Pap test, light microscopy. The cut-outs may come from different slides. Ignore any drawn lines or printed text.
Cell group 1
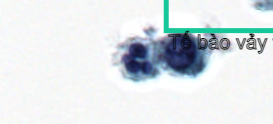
{"finding": "neutrophil(s)"}
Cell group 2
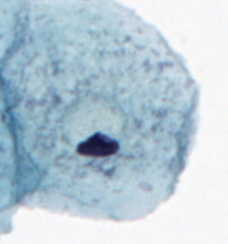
{"finding": "superficial squamous cell(s)", "category": "normal cellular component"}
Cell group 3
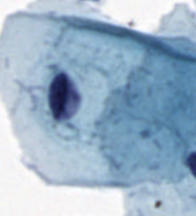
{"finding": "superficial squamous cell(s)", "category": "normal cellular component"}
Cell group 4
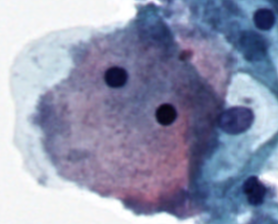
{"finding": "Gardnerella vaginalis", "category": "organism"}
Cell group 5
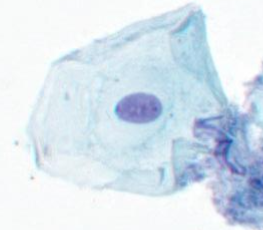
{"finding": "intermediate squamous cell(s)", "category": "normal cellular component"}